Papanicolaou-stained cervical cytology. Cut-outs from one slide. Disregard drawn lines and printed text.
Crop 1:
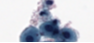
Parabasal cell(s).
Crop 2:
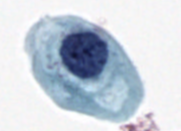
Interpretation: parabasal cell(s).
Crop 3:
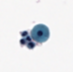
This shows parabasal cell(s).
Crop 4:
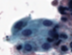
Squamous metaplasia.